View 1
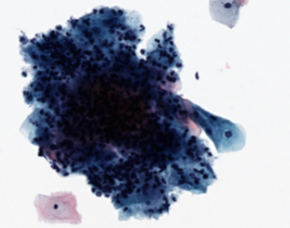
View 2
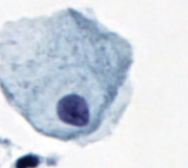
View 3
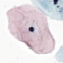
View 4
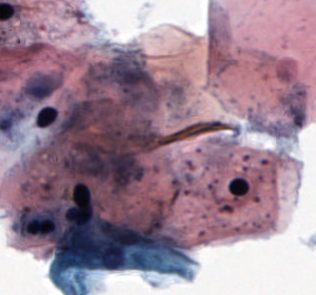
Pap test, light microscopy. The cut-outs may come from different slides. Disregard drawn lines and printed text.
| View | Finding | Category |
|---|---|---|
| 1 | neutrophil(s) | - |
| 2 | intermediate squamous cell(s) | normal cellular component |
| 3 | superficial squamous cell(s) | normal cellular component |
| 4 | superficial squamous cell(s) | normal cellular component |